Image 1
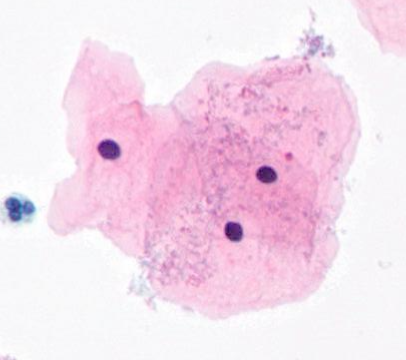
Cervical Pap test under the microscope.
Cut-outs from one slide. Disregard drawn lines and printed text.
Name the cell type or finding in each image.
The finding here is superficial squamous cell(s).
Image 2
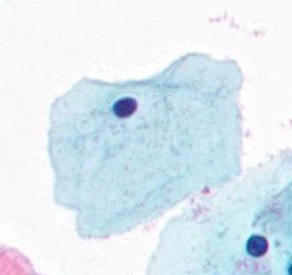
This shows superficial squamous cell(s).
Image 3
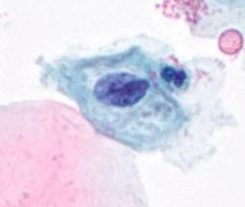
The finding here is LSIL.
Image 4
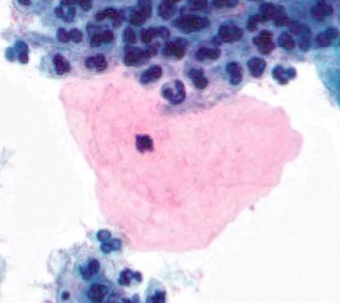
Interpretation: superficial squamous cell(s).
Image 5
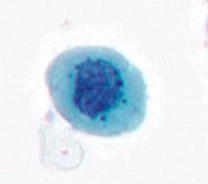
Interpretation: ASC-H.
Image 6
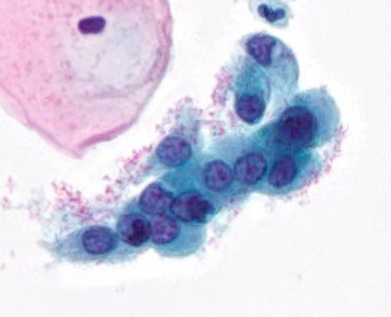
Seen here: endocervical glandular cell(s) (category: normal cellular component).